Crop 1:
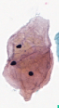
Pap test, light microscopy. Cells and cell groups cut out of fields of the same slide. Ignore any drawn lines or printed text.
Interpretation: superficial squamous cell(s).
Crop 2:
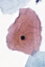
Superficial squamous cell(s). Category: normal cellular component.
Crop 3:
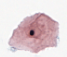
The finding here is superficial squamous cell(s).
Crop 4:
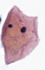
Interpretation: superficial squamous cell(s).
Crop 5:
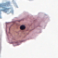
Superficial squamous cell(s). Category: normal cellular component.